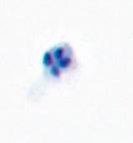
Cervical Pap test under the microscope.
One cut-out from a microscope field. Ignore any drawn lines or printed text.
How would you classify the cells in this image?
Interpretation: polymorphonuclear neutrophil(s).